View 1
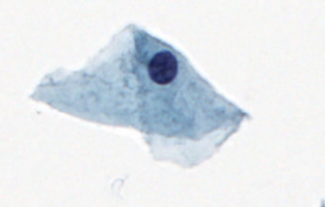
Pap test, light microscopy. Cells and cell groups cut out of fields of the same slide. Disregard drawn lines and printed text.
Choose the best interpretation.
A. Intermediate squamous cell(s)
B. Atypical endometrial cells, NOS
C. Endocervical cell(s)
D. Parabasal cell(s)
A. Intermediate squamous cell(s)
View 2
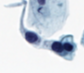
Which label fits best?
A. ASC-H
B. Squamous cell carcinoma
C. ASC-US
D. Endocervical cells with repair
A. ASC-H
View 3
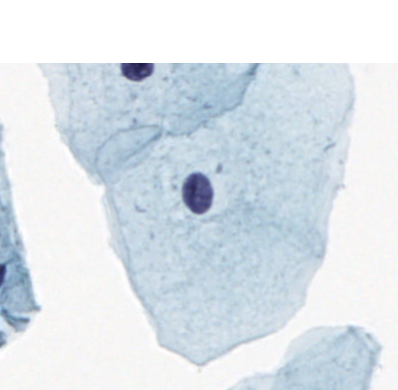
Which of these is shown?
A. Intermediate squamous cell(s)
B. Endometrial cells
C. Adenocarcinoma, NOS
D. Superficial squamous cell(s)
A. Intermediate squamous cell(s)